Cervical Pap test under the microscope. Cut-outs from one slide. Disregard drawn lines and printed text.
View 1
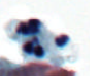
Finding: polymorphonuclear neutrophil(s)
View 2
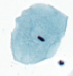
Finding: superficial squamous cell(s)
Category: normal cellular component